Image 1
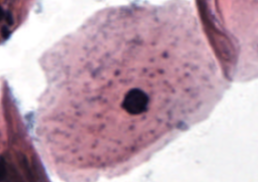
Papanicolaou-stained cervical cytology.
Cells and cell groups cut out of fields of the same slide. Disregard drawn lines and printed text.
Finding: superficial squamous cell(s)
Category: normal cellular component
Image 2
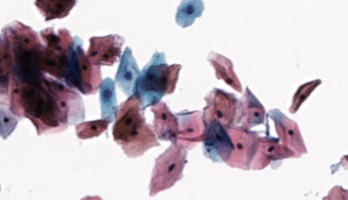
Finding: superficial squamous cell(s)
Category: normal cellular component
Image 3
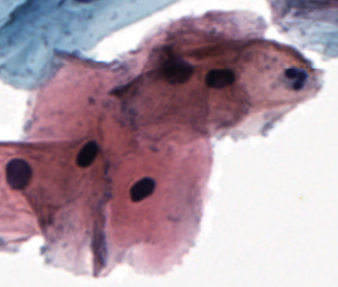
Finding: superficial squamous cell(s)
Category: normal cellular component
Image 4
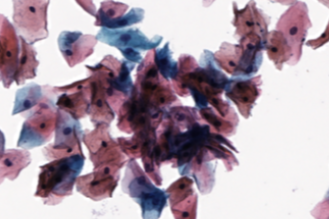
Finding: superficial squamous cell(s)
Category: normal cellular component
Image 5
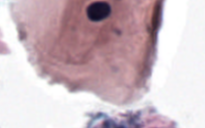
Finding: superficial squamous cell(s)
Category: normal cellular component